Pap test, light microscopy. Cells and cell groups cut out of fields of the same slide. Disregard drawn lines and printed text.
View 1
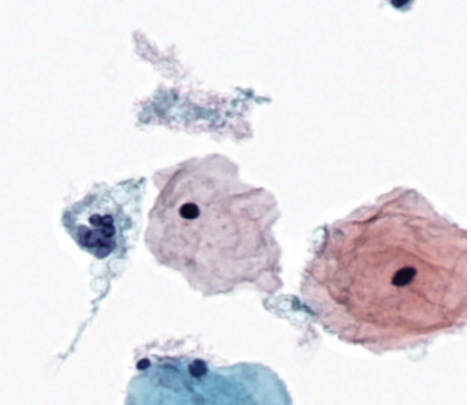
The finding here is superficial squamous cell(s).
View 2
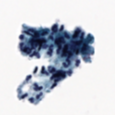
The finding here is neutrophil(s).
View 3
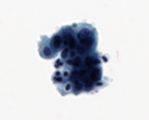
Parabasal cell(s). Category: normal cellular component.
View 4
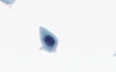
HSIL.
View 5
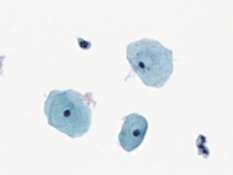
Intermediate squamous cell(s). Category: normal cellular component.
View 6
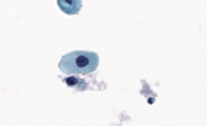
Read as atypical squamous cells of undetermined significance (ASC-US).
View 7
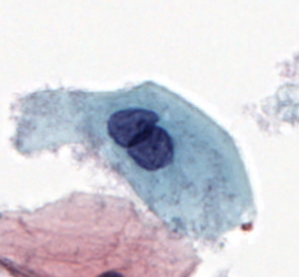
Low-grade squamous intraepithelial lesion (LSIL).
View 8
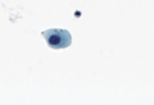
Parabasal cell(s).